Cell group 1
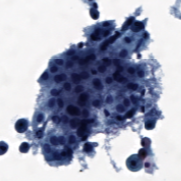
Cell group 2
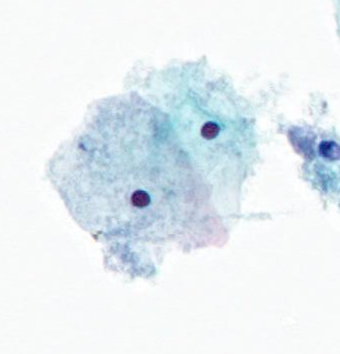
Cervical Pap test under the microscope.
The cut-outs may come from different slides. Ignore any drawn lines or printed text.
Cell group 1: parabasal cell(s)
Cell group 2: superficial squamous cell(s)